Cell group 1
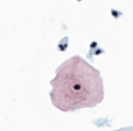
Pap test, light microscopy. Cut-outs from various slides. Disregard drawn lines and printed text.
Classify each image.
This shows superficial squamous cell(s).
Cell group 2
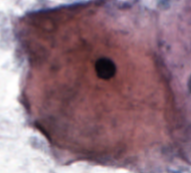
Superficial squamous cell(s).
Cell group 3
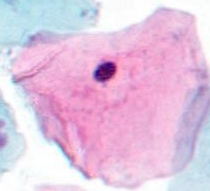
Superficial squamous cell(s). Category: normal cellular component.
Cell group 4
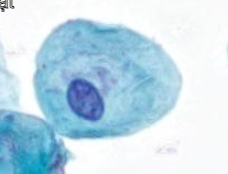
The finding here is ASC-US.
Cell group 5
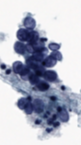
The finding here is endometrial cells.
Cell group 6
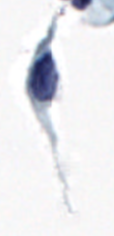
Seen here: endocervical cell(s) (category: normal cellular component).
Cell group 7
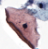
This shows superficial squamous cell(s).
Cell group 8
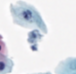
Seen here: Trichomonas vaginalis (category: organism).